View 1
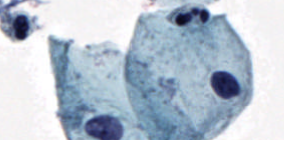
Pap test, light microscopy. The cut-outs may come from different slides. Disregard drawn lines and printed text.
Intermediate squamous cell(s). Category: normal cellular component.
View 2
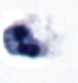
Neutrophil(s).
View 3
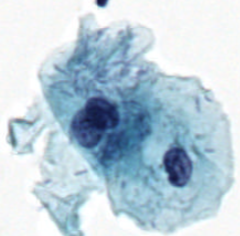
Seen here: atypical squamous cells of undetermined significance (ASC-US) (category: epithelial cell abnormality, squamous).
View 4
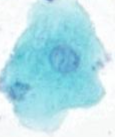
Intermediate squamous cell(s).
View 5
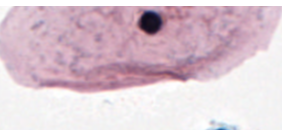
Superficial squamous cell(s).
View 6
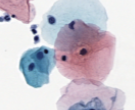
Superficial squamous cell(s). Category: normal cellular component.
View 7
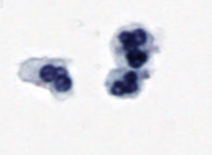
Read as neutrophil(s).
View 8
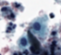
Parabasal cell(s). Category: normal cellular component.